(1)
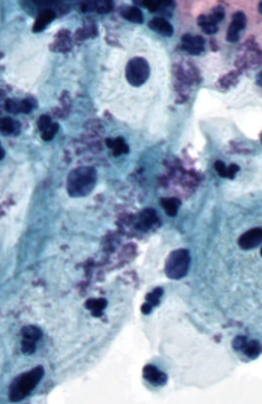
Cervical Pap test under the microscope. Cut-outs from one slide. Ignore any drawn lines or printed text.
Intermediate squamous cell(s). Category: normal cellular component.
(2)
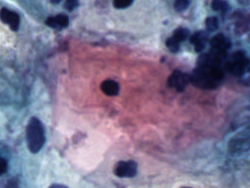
Superficial squamous cell(s). Category: normal cellular component.
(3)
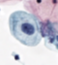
Seen here: parabasal cell(s) (category: normal cellular component).
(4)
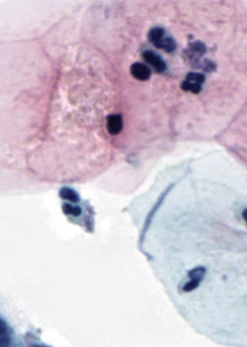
Read as superficial squamous cell(s).
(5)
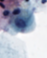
Squamous metaplasia. Category: non-neoplastic finding.
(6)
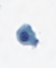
Read as squamous metaplasia.